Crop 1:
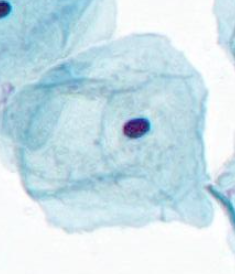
Cervical cytology, Papanicolaou stain.
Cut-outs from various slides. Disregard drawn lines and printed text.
{"finding": "superficial squamous cell(s)", "category": "normal cellular component"}
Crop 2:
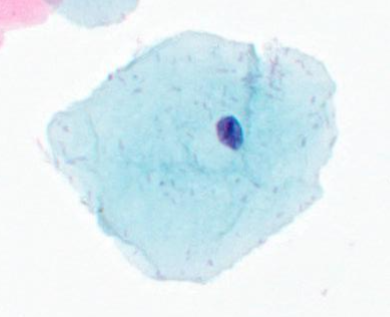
{"finding": "intermediate squamous cell(s)", "category": "normal cellular component"}
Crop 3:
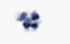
{"finding": "neutrophil(s)"}
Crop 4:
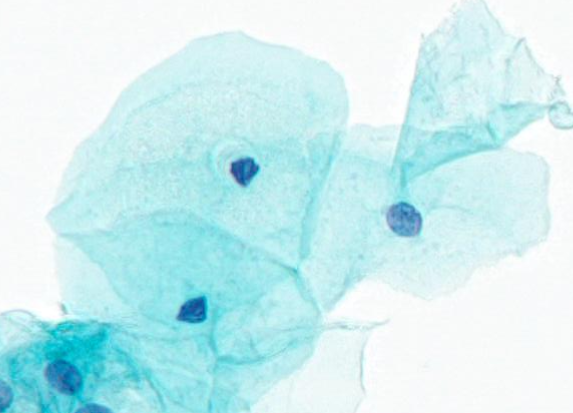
{"finding": "intermediate squamous cell(s)", "category": "normal cellular component"}
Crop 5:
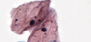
{"finding": "superficial squamous cell(s)", "category": "normal cellular component"}
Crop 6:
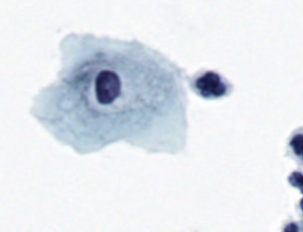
{"finding": "intermediate squamous cell(s)", "category": "normal cellular component"}
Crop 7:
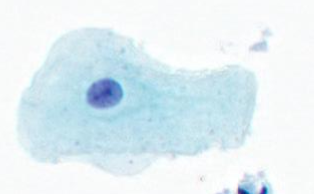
{"finding": "intermediate squamous cell(s)", "category": "normal cellular component"}
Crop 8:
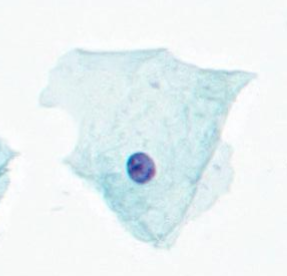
{"finding": "superficial squamous cell(s)", "category": "normal cellular component"}